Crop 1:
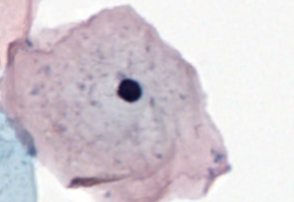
Gynecologic cytology (Pap test).
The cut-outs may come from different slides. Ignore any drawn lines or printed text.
Superficial squamous cell(s).
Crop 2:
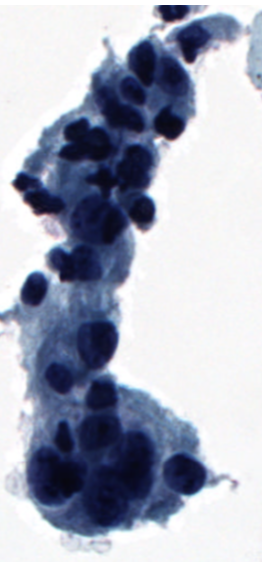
The finding here is high-grade squamous intraepithelial lesion (HSIL).
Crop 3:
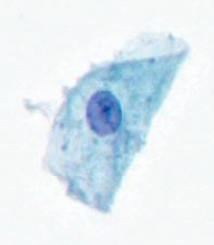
This shows intermediate squamous cell(s).
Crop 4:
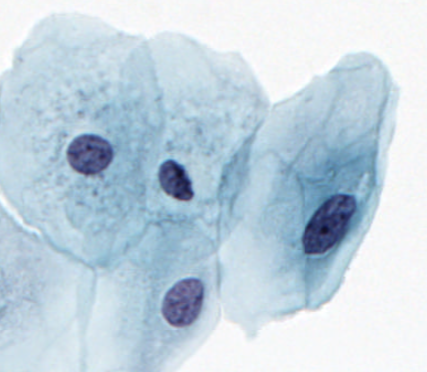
Seen here: atypical squamous cells of undetermined significance (ASC-US) (category: epithelial cell abnormality, squamous).
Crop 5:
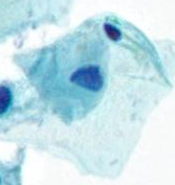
Interpretation: intermediate squamous cell(s).
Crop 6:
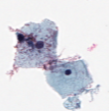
Interpretation: intermediate squamous cell(s).